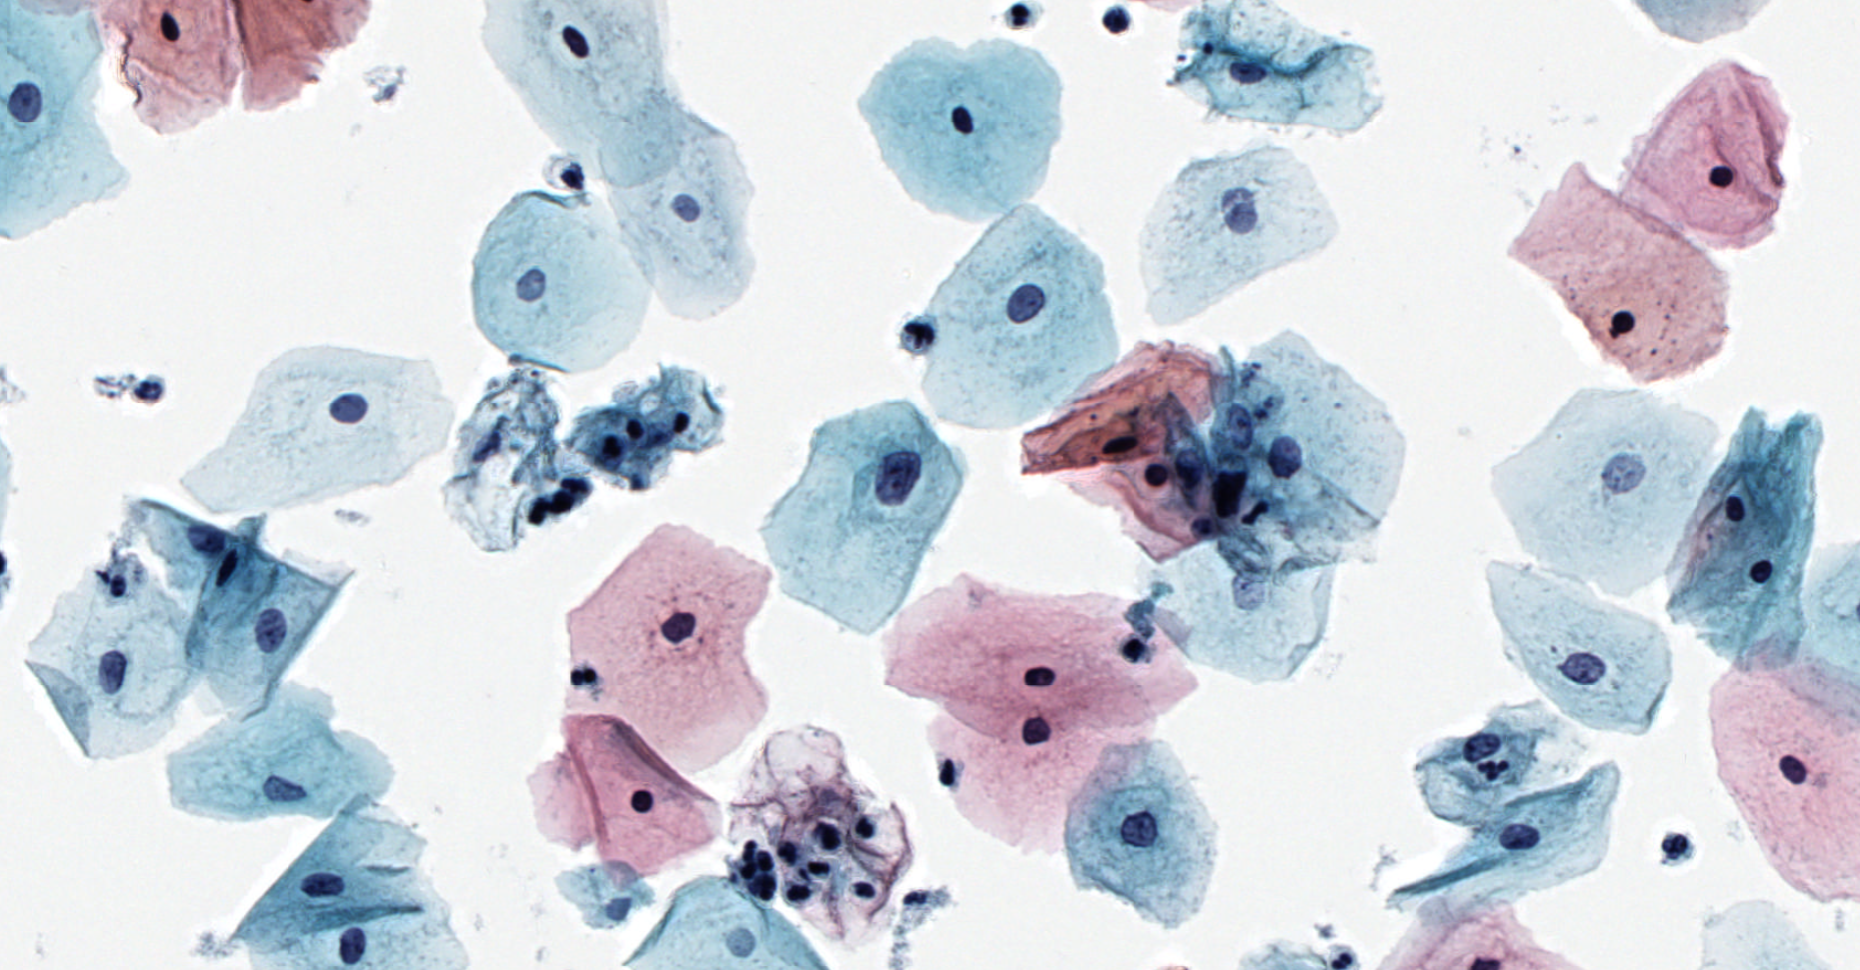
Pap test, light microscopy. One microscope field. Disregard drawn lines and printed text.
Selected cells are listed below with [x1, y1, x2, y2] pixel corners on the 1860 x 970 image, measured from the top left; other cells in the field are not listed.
1. Intermediate squamous cell(s): [163, 296, 493, 602]
2. Intermediate squamous cell(s): [545, 54, 821, 278]
3. Intermediate squamous cell(s): [1007, 744, 1271, 945]
4. Intermediate squamous cell(s): [1097, 88, 1396, 330]
5. Intermediate squamous cell(s): [1473, 357, 1774, 631]